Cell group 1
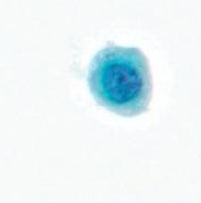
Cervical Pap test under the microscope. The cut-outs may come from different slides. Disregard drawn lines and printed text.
Finding: squamous metaplasia
Category: non-neoplastic finding
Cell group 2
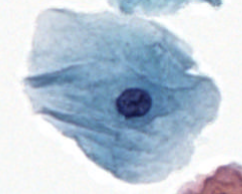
Finding: intermediate squamous cell(s)
Category: normal cellular component
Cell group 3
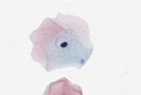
Finding: superficial squamous cell(s)
Category: normal cellular component
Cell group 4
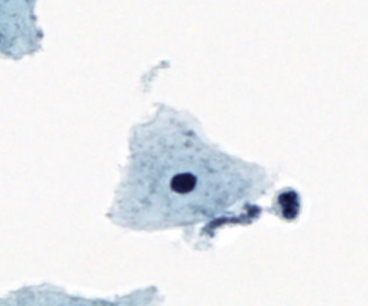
Finding: intermediate squamous cell(s)
Category: normal cellular component
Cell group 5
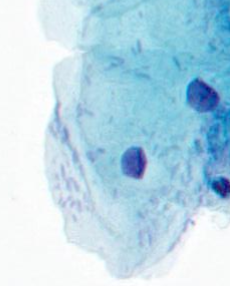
Finding: intermediate squamous cell(s)
Category: normal cellular component